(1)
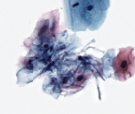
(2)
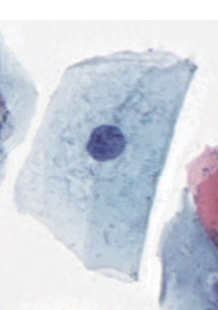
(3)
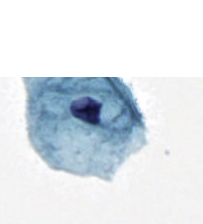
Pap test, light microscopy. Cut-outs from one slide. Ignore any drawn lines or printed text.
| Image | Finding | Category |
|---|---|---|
| 1 | fungal organisms morphologically consistent with Candida spp. | organism |
| 2 | intermediate squamous cell(s) | normal cellular component |
| 3 | intermediate squamous cell(s) | normal cellular component |